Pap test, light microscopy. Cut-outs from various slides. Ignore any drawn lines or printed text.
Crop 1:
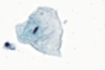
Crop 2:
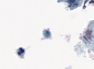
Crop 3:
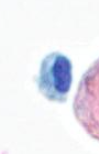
Crop 1: superficial squamous cell(s)
Crop 2: Trichomonas vaginalis
Crop 3: histiocyte(s)